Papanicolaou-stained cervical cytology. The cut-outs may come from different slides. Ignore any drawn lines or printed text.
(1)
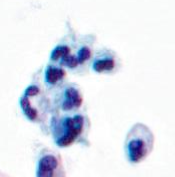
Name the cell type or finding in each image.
Neutrophil(s).
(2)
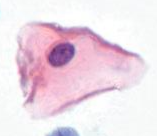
Seen here: keratotic change (category: non-neoplastic finding).